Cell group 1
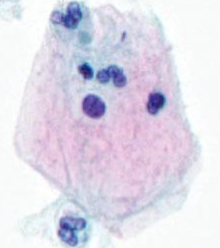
Cervical Pap test under the microscope.
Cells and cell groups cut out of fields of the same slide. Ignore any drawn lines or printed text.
Seen here: superficial squamous cell(s) (category: normal cellular component).
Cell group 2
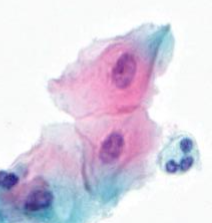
Keratotic change. Category: non-neoplastic finding.
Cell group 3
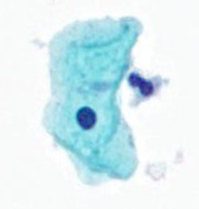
This shows superficial squamous cell(s).
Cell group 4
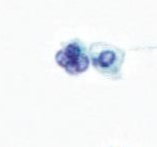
Read as polymorphonuclear neutrophil(s).